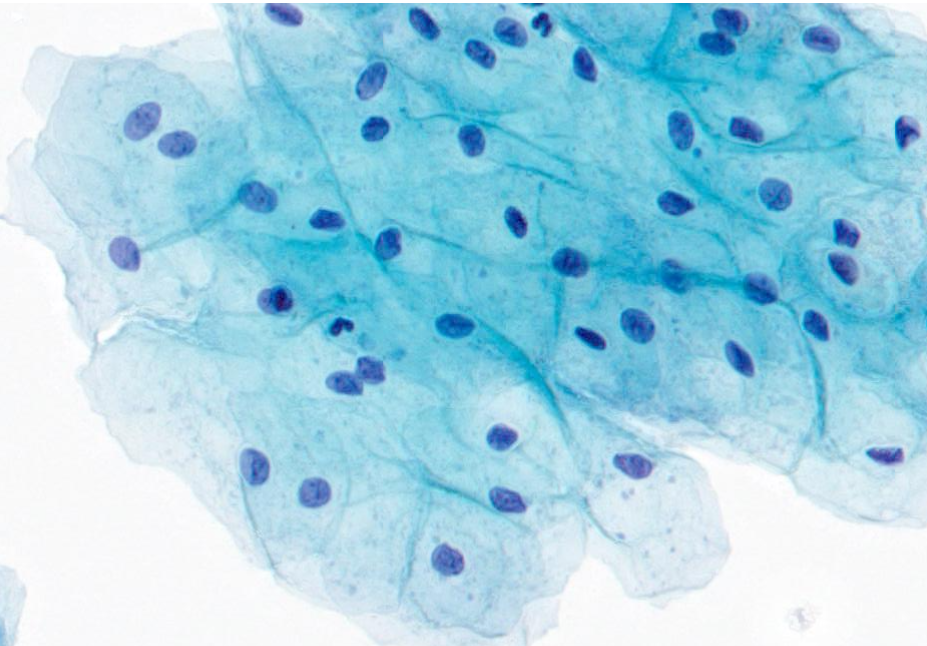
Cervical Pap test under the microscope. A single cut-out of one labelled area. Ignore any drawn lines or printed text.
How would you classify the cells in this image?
Read as intermediate squamous cell(s).